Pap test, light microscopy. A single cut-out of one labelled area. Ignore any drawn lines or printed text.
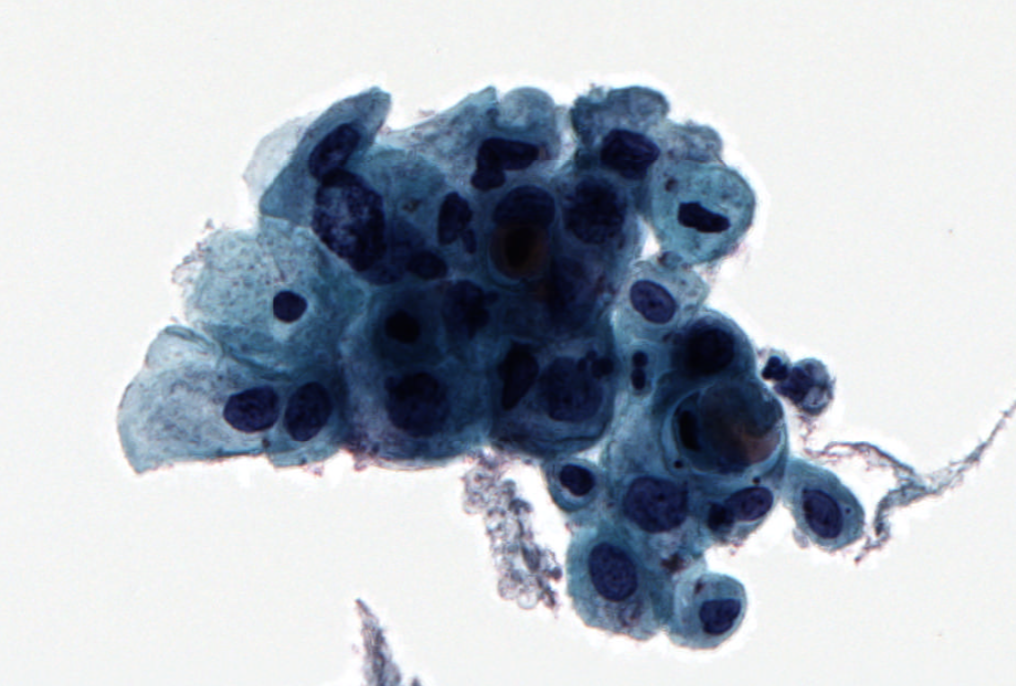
{"finding": "HSIL", "category": "epithelial cell abnormality, squamous"}